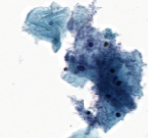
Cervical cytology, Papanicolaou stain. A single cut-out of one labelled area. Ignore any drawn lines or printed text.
Gardnerella vaginalis (shift in flora suggestive of bacterial vaginosis).